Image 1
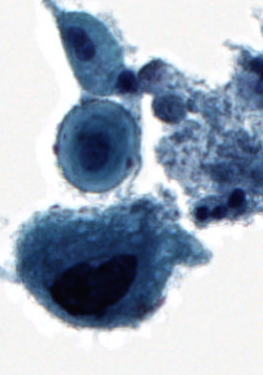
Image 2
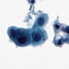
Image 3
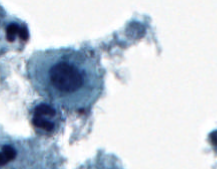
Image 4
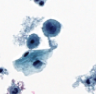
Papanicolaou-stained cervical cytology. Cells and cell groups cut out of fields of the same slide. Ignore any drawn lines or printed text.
Image 1: atypical squamous cells, cannot exclude HSIL (ASC-H)
Image 2: parabasal cell(s)
Image 3: parabasal cell(s)
Image 4: parabasal cell(s)